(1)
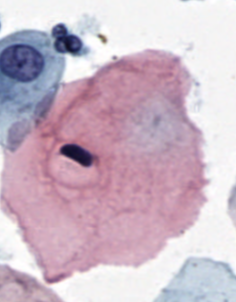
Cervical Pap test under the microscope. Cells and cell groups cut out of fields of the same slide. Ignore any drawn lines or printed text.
Finding: superficial squamous cell(s)
Category: normal cellular component
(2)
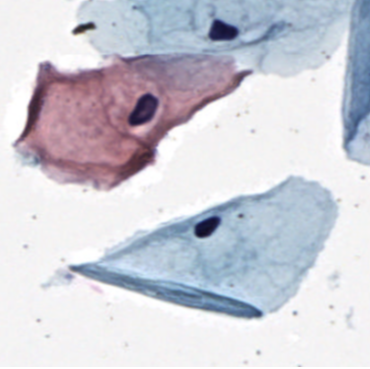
Finding: superficial squamous cell(s)
Category: normal cellular component
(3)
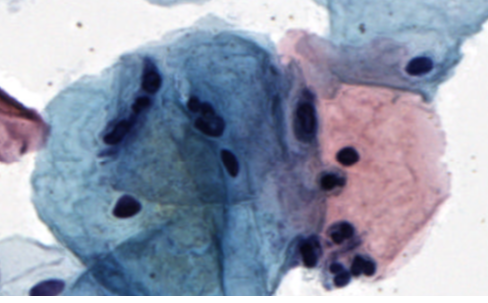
Finding: superficial squamous cell(s)
Category: normal cellular component
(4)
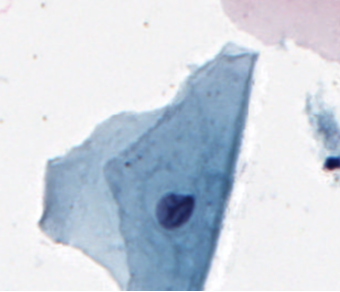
Finding: intermediate squamous cell(s)
Category: normal cellular component
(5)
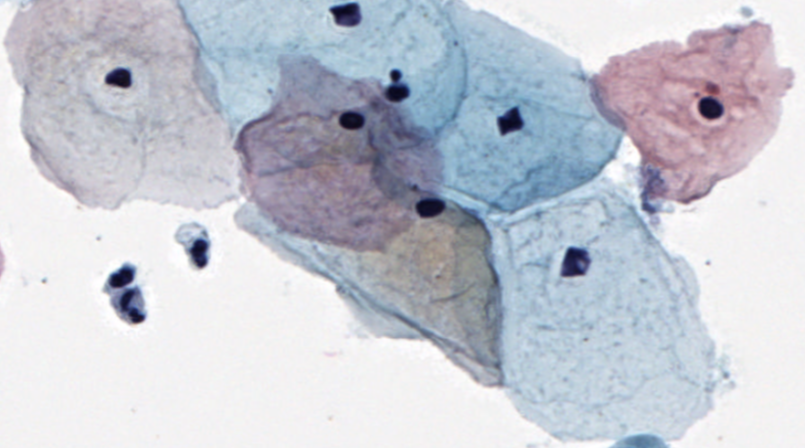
Finding: superficial squamous cell(s)
Category: normal cellular component
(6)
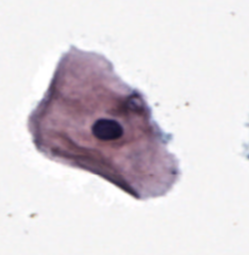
Finding: superficial squamous cell(s)
Category: normal cellular component